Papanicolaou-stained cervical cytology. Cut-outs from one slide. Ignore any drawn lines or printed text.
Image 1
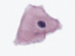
This shows superficial squamous cell(s).
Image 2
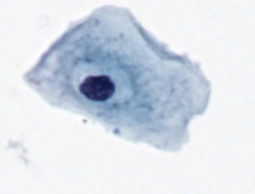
Interpretation: intermediate squamous cell(s).